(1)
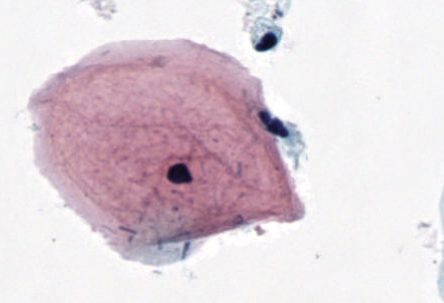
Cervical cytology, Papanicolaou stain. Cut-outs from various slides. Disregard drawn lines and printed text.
Finding: superficial squamous cell(s)
Category: normal cellular component
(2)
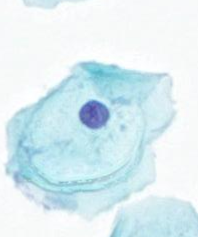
Finding: intermediate squamous cell(s)
Category: normal cellular component
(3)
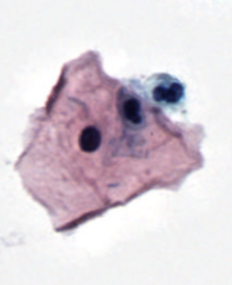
Finding: superficial squamous cell(s)
Category: normal cellular component
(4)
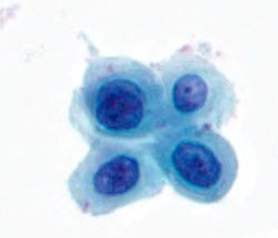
Finding: ASC-H
Category: epithelial cell abnormality, squamous
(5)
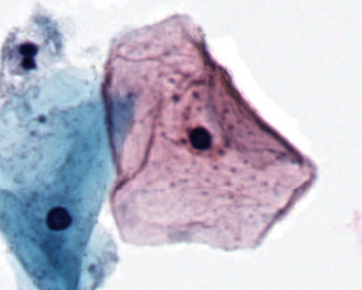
Finding: superficial squamous cell(s)
Category: normal cellular component